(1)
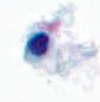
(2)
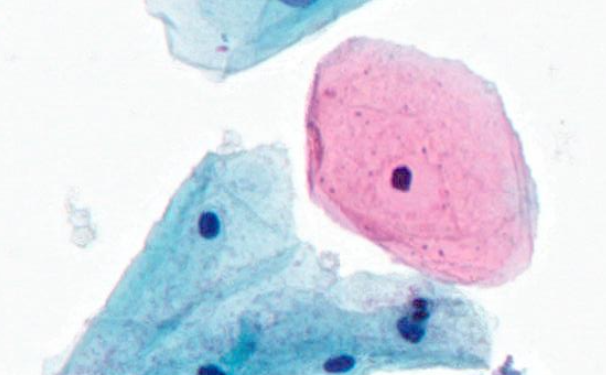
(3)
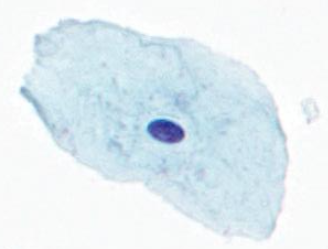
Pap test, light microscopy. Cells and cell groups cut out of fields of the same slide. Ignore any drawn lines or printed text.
{"image_1": "neutrophil(s)", "image_2": "superficial squamous cell(s)", "image_3": "superficial squamous cell(s)"}